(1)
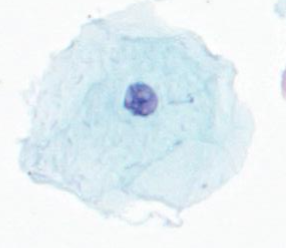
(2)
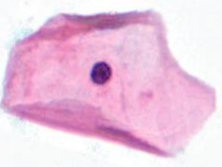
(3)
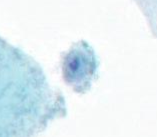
Papanicolaou-stained cervical cytology.
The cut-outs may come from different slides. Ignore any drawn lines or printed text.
{"image_1": "intermediate squamous cell(s)", "image_2": "superficial squamous cell(s)", "image_3": "Trichomonas vaginalis"}